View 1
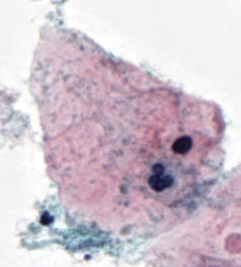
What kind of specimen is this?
Cervical Pap test under the microscope.
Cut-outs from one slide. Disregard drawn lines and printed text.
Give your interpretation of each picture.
Read as superficial squamous cell(s).
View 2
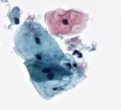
Interpretation: superficial squamous cell(s).
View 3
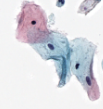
This shows superficial squamous cell(s).
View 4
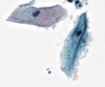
This shows superficial squamous cell(s).
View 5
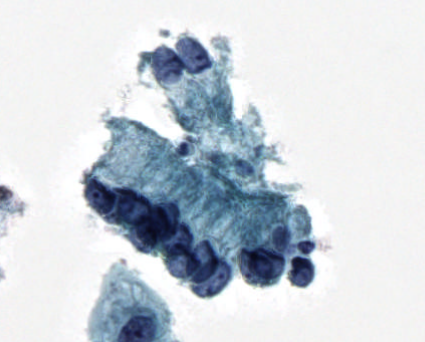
Endocervical cell(s).
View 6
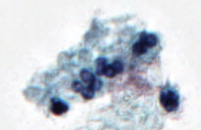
Read as polymorphonuclear neutrophil(s).
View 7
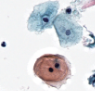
Superficial squamous cell(s). Category: normal cellular component.
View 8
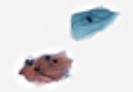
Seen here: superficial squamous cell(s) (category: normal cellular component).